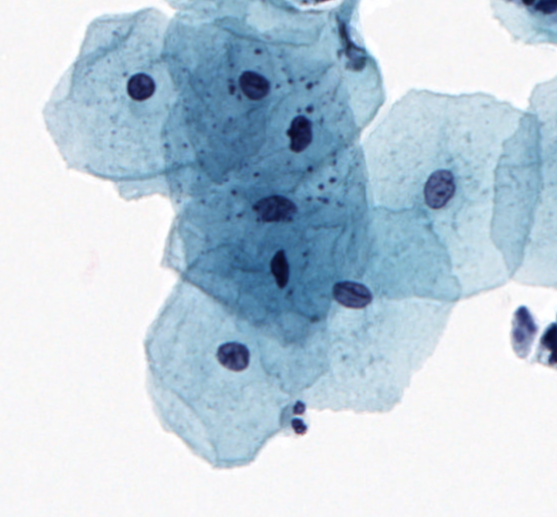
Pap test, light microscopy.
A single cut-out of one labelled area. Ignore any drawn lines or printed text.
This shows intermediate squamous cell(s).